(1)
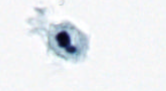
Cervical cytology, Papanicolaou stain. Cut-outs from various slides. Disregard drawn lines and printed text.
Read as neutrophil(s).
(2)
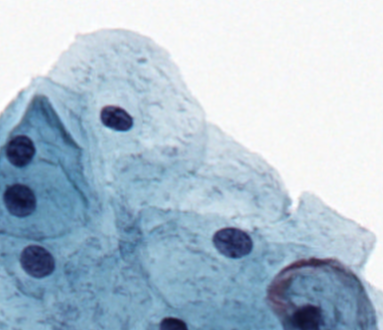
Interpretation: intermediate squamous cell(s).